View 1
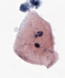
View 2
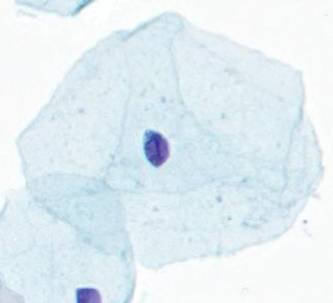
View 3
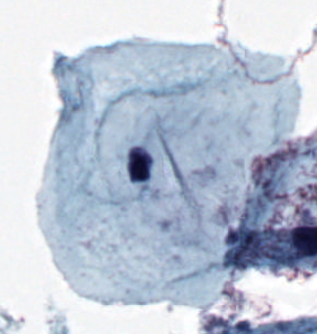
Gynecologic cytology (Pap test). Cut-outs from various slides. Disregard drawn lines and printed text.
View 1: superficial squamous cell(s)
View 2: intermediate squamous cell(s)
View 3: superficial squamous cell(s)